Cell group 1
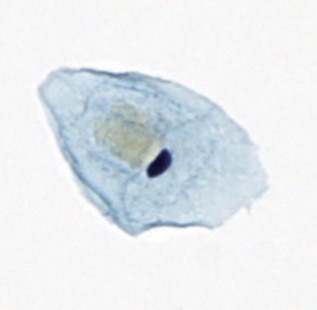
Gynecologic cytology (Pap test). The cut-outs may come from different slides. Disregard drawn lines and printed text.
{"finding": "superficial squamous cell(s)", "category": "normal cellular component"}
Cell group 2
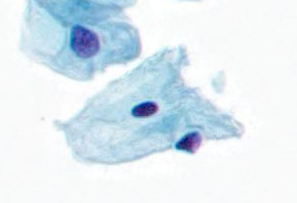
{"finding": "superficial squamous cell(s)", "category": "normal cellular component"}
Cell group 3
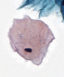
{"finding": "superficial squamous cell(s)", "category": "normal cellular component"}
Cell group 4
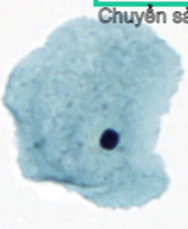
{"finding": "superficial squamous cell(s)", "category": "normal cellular component"}
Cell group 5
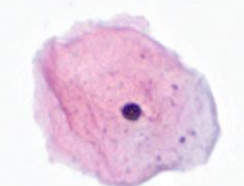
{"finding": "superficial squamous cell(s)", "category": "normal cellular component"}